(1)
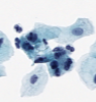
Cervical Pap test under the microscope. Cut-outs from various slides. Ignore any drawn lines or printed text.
Read as polymorphonuclear neutrophil(s).
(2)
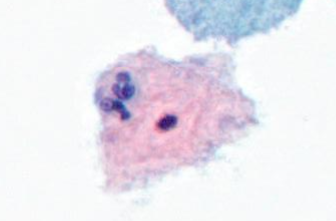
Seen here: superficial squamous cell(s) (category: normal cellular component).
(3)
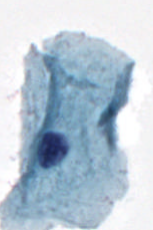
This shows intermediate squamous cell(s).
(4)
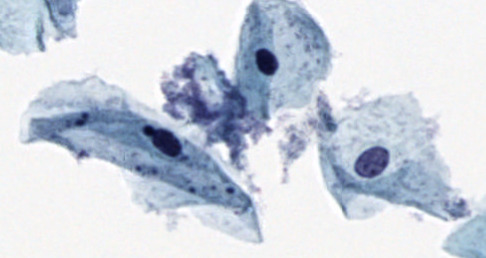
Intermediate squamous cell(s).
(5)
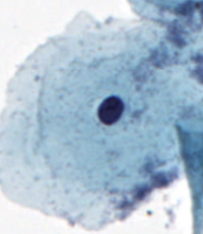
Seen here: superficial squamous cell(s) (category: normal cellular component).